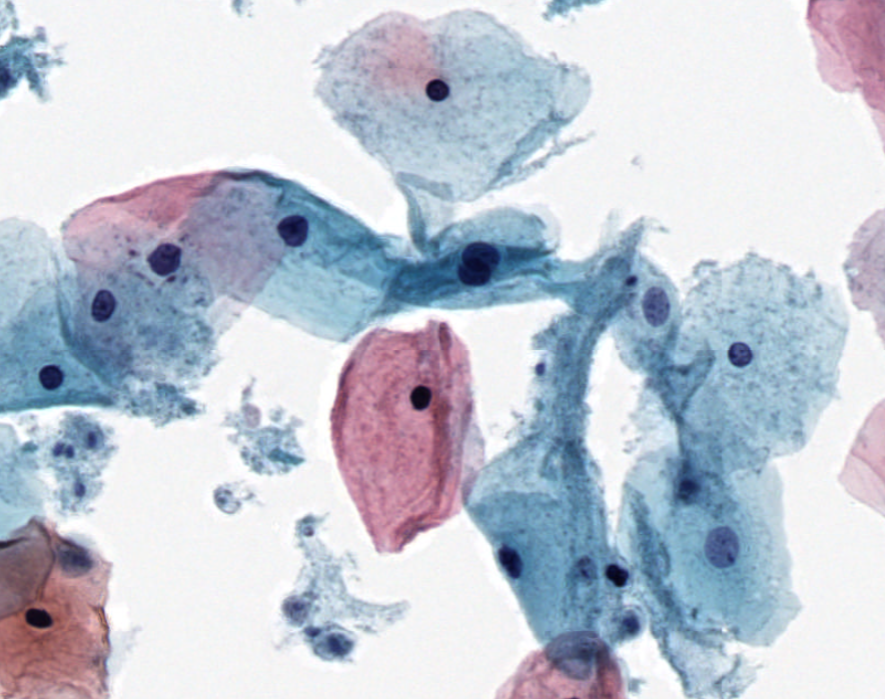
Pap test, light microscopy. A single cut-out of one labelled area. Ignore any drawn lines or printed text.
Gardnerella vaginalis (shift in flora suggestive of bacterial vaginosis).